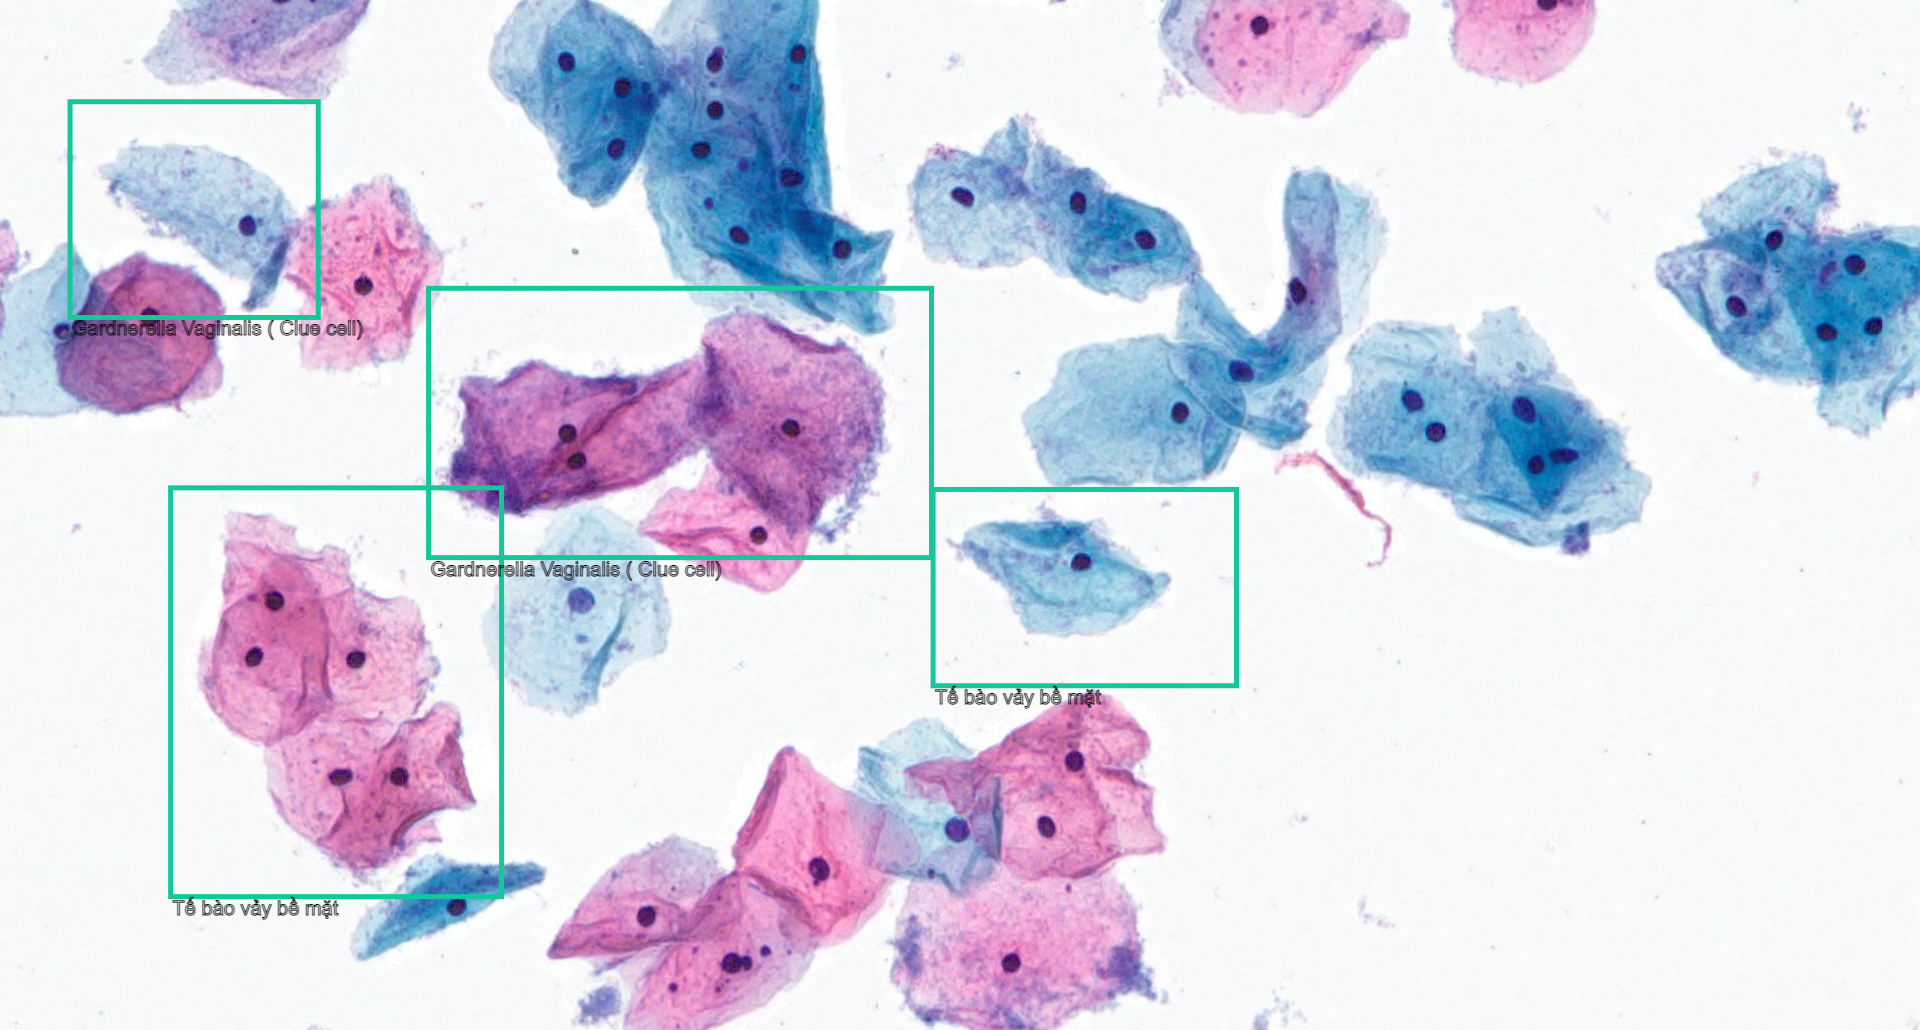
Papanicolaou-stained cervical cytology.
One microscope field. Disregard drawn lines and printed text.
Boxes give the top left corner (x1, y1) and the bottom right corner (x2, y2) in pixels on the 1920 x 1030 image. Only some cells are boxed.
Gardnerella vaginalis (shift in flora suggestive of bacterial vaginosis) at x1=70, y1=102, x2=318, y2=317
Superficial squamous cell(s) at x1=171, y1=488, x2=502, y2=897
Gardnerella vaginalis (shift in flora suggestive of bacterial vaginosis) at x1=429, y1=288, x2=931, y2=558
Superficial squamous cell(s) at x1=933, y1=489, x2=1236, y2=686
Superficial squamous cell(s) at x1=1316, y1=292, x2=1674, y2=605